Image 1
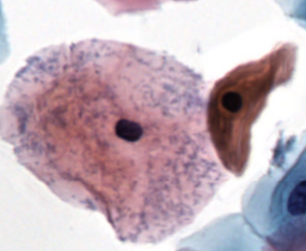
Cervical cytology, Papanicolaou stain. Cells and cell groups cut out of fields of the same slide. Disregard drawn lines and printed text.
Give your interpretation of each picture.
Interpretation: superficial squamous cell(s).
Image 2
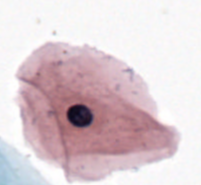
This shows superficial squamous cell(s).
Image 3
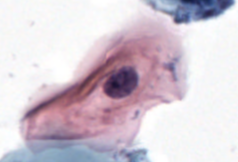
ASC-US.
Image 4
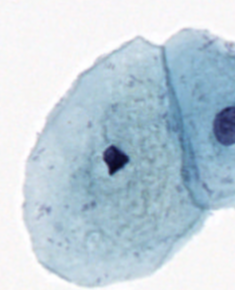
This shows superficial squamous cell(s).
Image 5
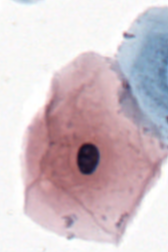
Seen here: superficial squamous cell(s) (category: normal cellular component).